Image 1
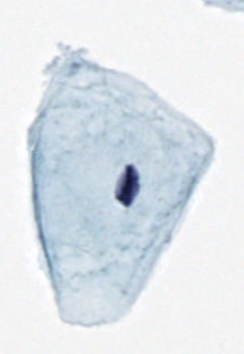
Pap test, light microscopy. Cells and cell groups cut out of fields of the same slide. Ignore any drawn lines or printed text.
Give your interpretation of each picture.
Intermediate squamous cell(s). Category: normal cellular component.
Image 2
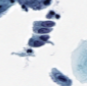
Seen here: endocervical glandular cell(s) (category: normal cellular component).
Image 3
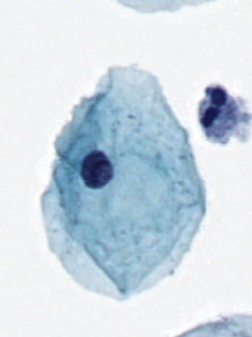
Interpretation: intermediate squamous cell(s).
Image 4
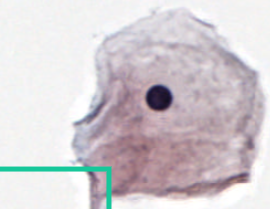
Seen here: superficial squamous cell(s) (category: normal cellular component).